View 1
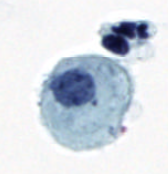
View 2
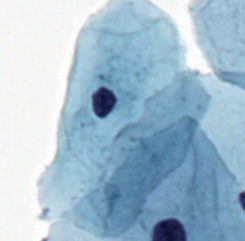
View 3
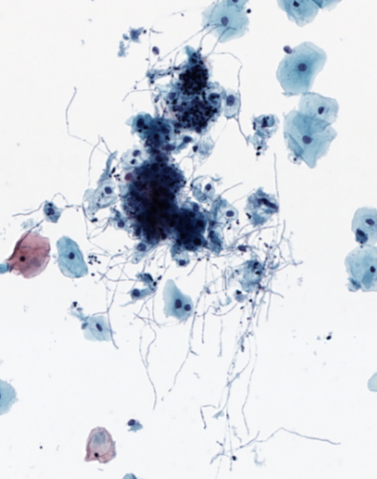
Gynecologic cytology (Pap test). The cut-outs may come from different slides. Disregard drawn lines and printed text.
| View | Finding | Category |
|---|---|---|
| 1 | parabasal cell(s) | normal cellular component |
| 2 | intermediate squamous cell(s) | normal cellular component |
| 3 | fungal organisms morphologically consistent with Candida spp. | organism |